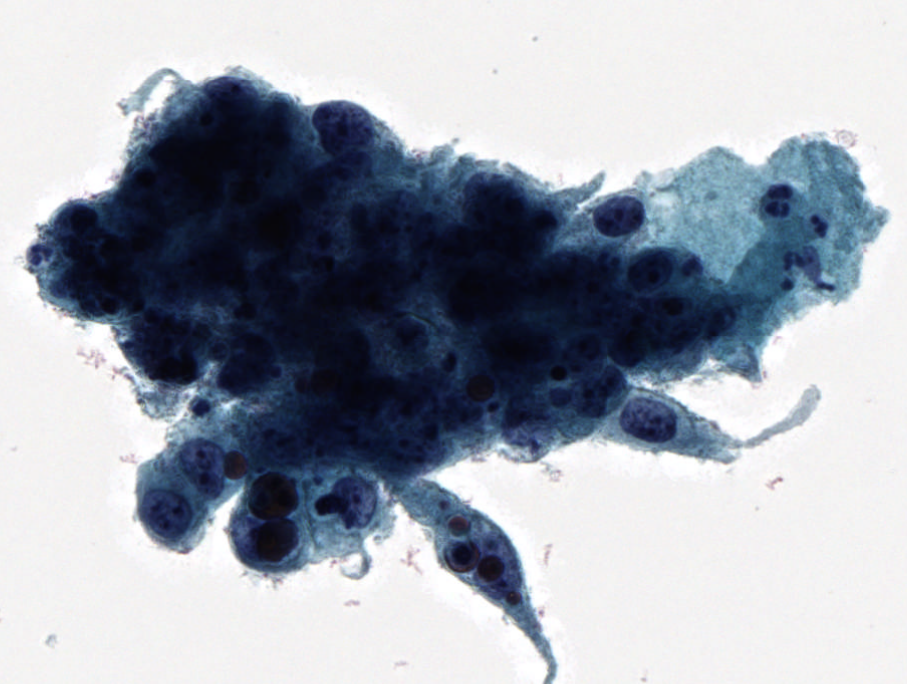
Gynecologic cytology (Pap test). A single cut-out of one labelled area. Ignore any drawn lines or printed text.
{"finding": "HSIL", "category": "epithelial cell abnormality, squamous"}